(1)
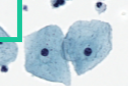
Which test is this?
Cervical Pap test under the microscope.
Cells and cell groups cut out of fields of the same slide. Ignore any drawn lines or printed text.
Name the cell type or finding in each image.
The finding here is intermediate squamous cell(s).
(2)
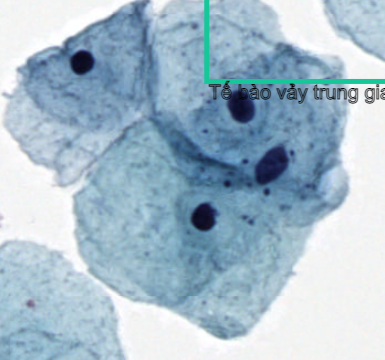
The finding here is intermediate squamous cell(s).
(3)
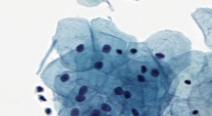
Read as intermediate squamous cell(s).